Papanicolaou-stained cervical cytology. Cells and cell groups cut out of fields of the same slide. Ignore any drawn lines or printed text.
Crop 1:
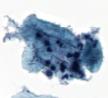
The finding here is neutrophil(s).
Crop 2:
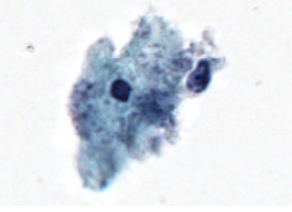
Shift in flora suggestive of bacterial vaginosis. Category: organism.
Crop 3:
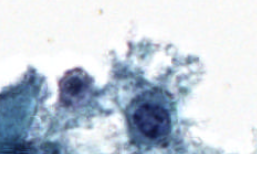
Shift in flora suggestive of bacterial vaginosis.
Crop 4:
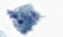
Shift in flora suggestive of bacterial vaginosis. Category: organism.
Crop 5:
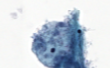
Shift in flora suggestive of bacterial vaginosis. Category: organism.
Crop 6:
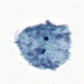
The finding here is shift in flora suggestive of bacterial vaginosis.